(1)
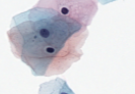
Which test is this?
Pap test, light microscopy.
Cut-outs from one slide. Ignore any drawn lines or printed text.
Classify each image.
Seen here: superficial squamous cell(s) (category: normal cellular component).
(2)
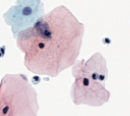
Read as superficial squamous cell(s).
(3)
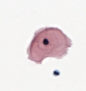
Seen here: superficial squamous cell(s) (category: normal cellular component).